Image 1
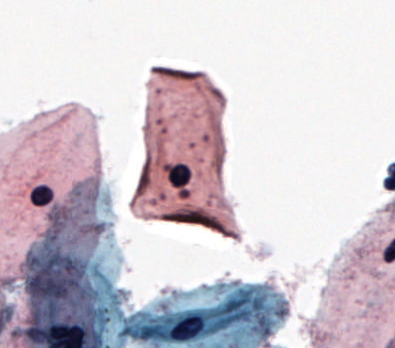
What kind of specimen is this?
Cervical Pap test under the microscope.
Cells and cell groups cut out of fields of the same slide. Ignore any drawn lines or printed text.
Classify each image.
The finding here is superficial squamous cell(s).
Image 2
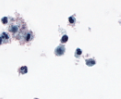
Interpretation: Trichomonas vaginalis.
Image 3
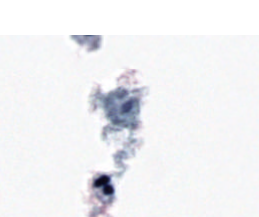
Trichomonas vaginalis.
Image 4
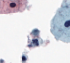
Interpretation: Trichomonas vaginalis.
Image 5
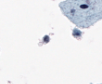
The finding here is Trichomonas vaginalis.